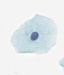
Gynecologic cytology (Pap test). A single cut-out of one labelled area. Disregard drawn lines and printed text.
Finding: intermediate squamous cell(s)
Category: normal cellular component